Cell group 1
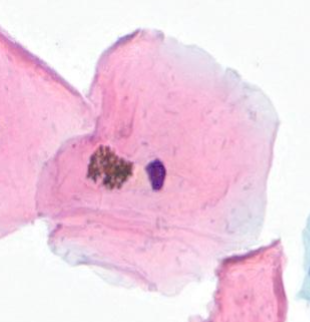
Cervical Pap test under the microscope.
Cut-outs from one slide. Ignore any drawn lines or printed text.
Superficial squamous cell(s).
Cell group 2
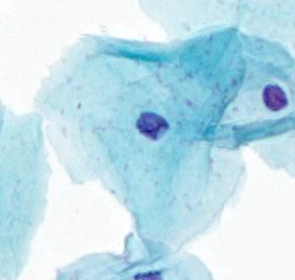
Seen here: intermediate squamous cell(s) (category: normal cellular component).
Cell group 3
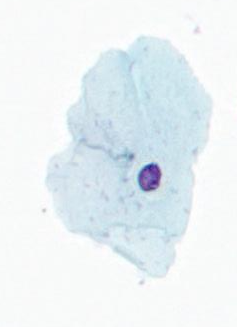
Read as intermediate squamous cell(s).
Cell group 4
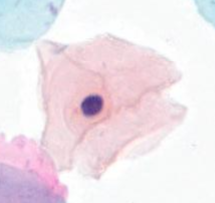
This shows superficial squamous cell(s).
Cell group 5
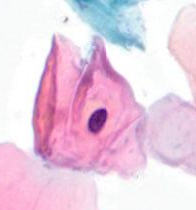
Read as superficial squamous cell(s).